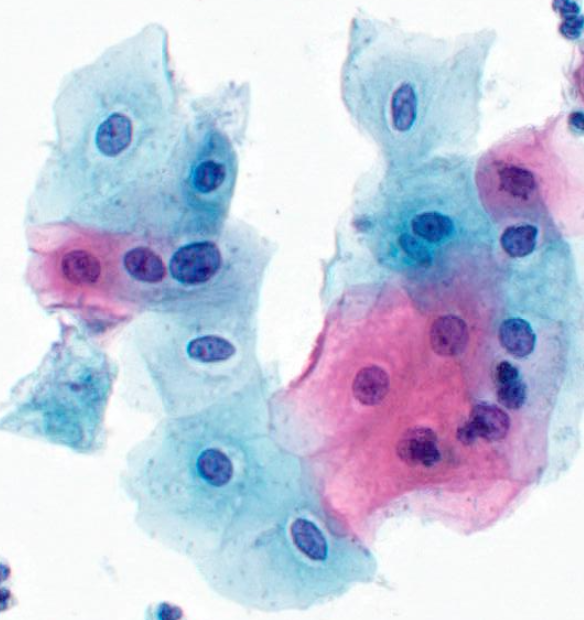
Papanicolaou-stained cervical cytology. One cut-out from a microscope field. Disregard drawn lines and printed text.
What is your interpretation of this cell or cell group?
Interpretation: atypical squamous cells of undetermined significance (ASC-US).